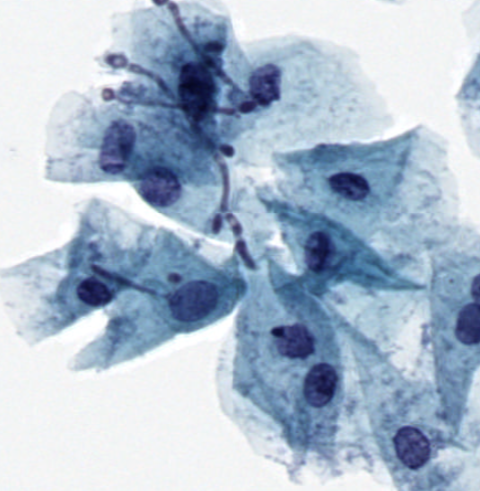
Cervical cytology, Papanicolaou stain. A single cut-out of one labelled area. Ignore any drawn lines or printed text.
This shows fungal organisms morphologically consistent with Candida spp.